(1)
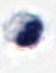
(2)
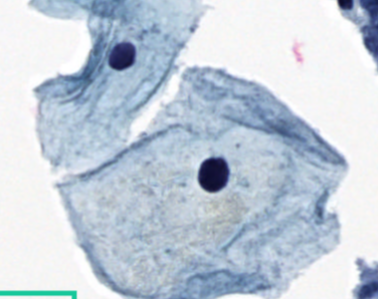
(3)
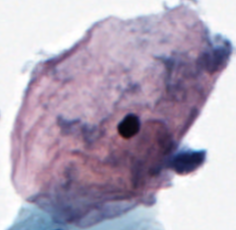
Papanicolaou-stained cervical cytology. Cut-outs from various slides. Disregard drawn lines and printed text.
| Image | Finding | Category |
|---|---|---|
| 1 | neutrophil(s) | - |
| 2 | intermediate squamous cell(s) | normal cellular component |
| 3 | superficial squamous cell(s) | normal cellular component |